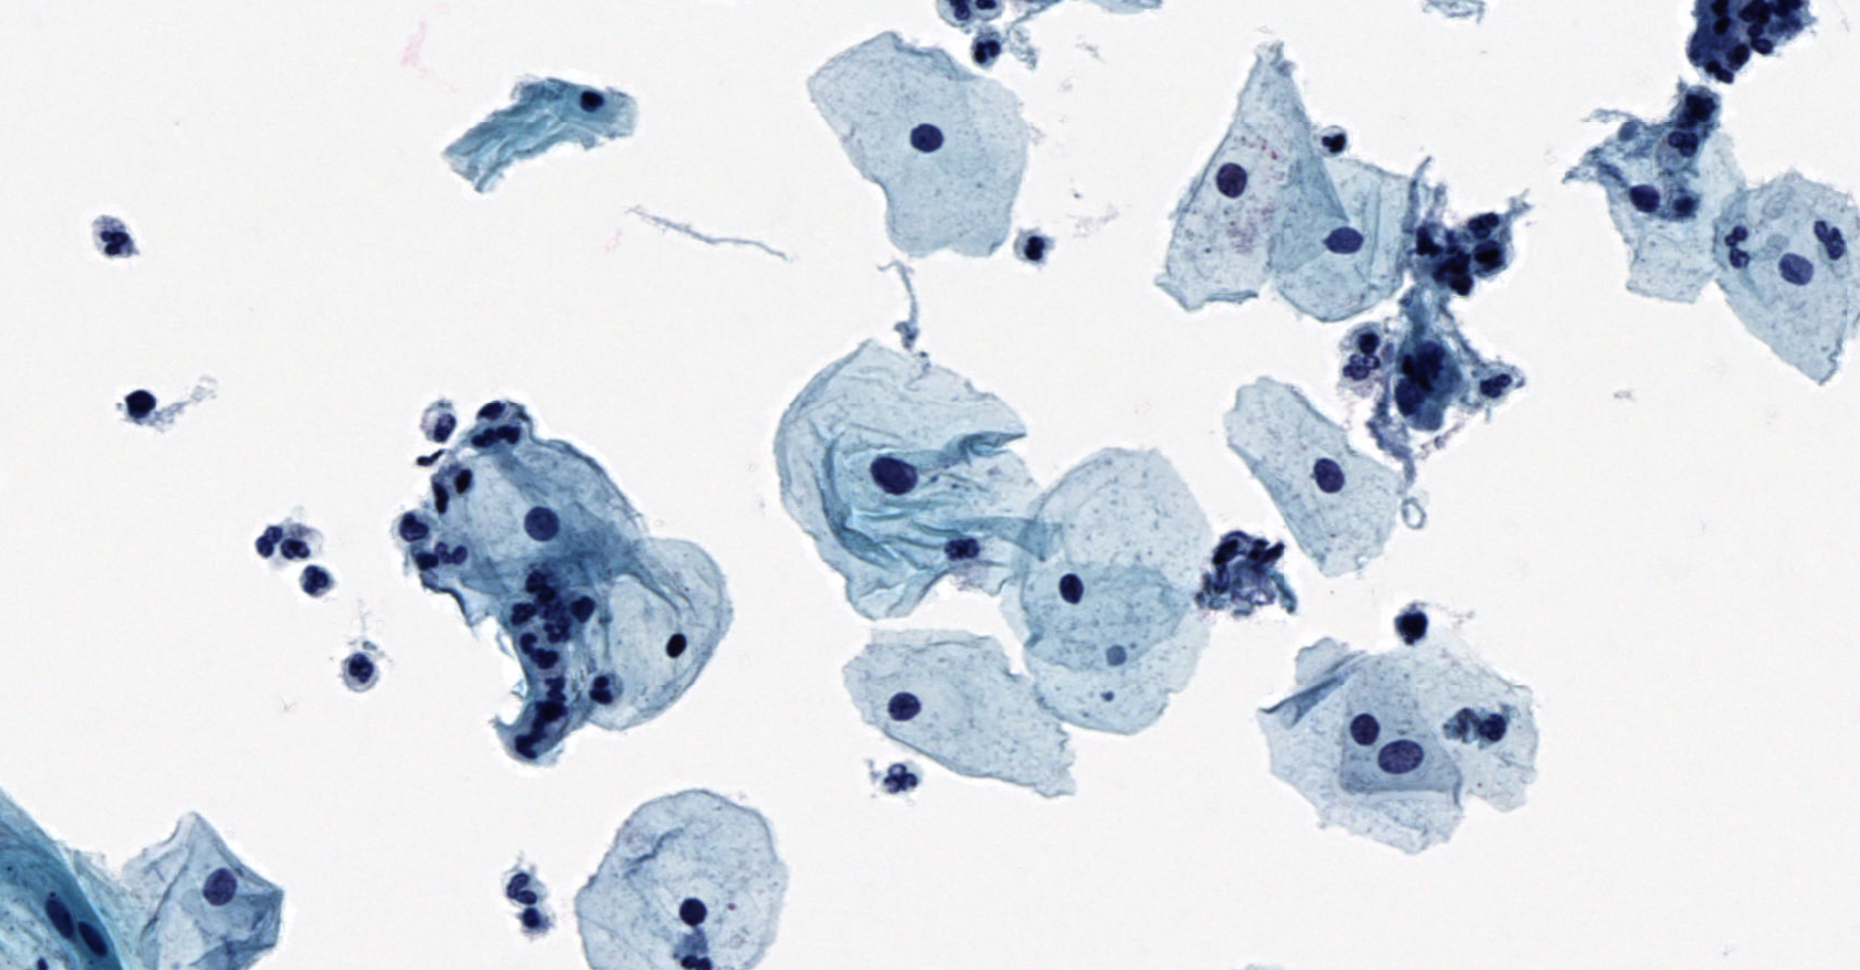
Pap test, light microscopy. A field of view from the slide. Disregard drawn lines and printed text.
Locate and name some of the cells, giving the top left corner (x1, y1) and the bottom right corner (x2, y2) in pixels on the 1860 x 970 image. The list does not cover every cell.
1. Intermediate squamous cell(s): x1=6, y1=775, x2=341, y2=965
2. Neutrophil(s): x1=74, y1=184, x2=214, y2=285
3. Neutrophil(s): x1=225, y1=501, x2=387, y2=713
4. Intermediate squamous cell(s): x1=400, y1=379, x2=686, y2=707
5. Neutrophil(s): x1=474, y1=849, x2=559, y2=947
6. Superficial squamous cell(s): x1=557, y1=768, x2=874, y2=970
7. Intermediate squamous cell(s): x1=736, y1=333, x2=1097, y2=639
8. Intermediate squamous cell(s): x1=793, y1=25, x2=1077, y2=285
9. Intermediate squamous cell(s): x1=1117, y1=38, x2=1436, y2=348
10. Intermediate squamous cell(s): x1=1209, y1=370, x2=1469, y2=602
11. Intermediate squamous cell(s): x1=1276, y1=622, x2=1626, y2=895
12. Intermediate squamous cell(s): x1=1602, y1=95, x2=1860, y2=410